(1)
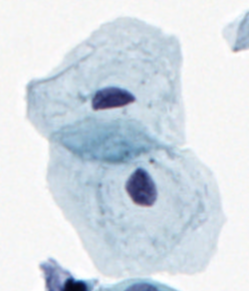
Pap test, light microscopy.
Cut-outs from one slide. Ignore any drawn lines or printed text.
Interpretation: intermediate squamous cell(s).
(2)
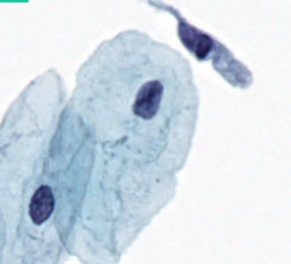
This shows intermediate squamous cell(s).
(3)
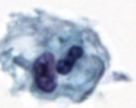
The finding here is low-grade squamous intraepithelial lesion (LSIL).